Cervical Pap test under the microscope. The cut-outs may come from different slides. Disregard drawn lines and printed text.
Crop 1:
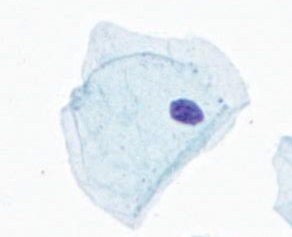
Finding: intermediate squamous cell(s)
Category: normal cellular component
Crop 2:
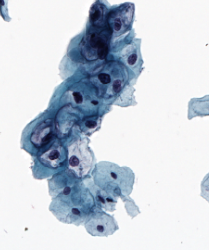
Finding: low-grade squamous intraepithelial lesion (LSIL)
Category: epithelial cell abnormality, squamous
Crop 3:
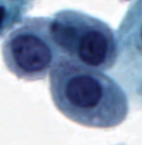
Finding: basal cell(s)
Category: normal cellular component
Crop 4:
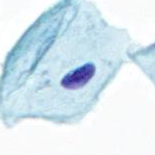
Finding: superficial squamous cell(s)
Category: normal cellular component